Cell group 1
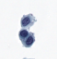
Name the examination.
Papanicolaou-stained cervical cytology.
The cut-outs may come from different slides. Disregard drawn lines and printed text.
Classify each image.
Endocervical cell(s).
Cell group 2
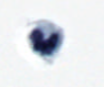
Interpretation: neutrophil(s).
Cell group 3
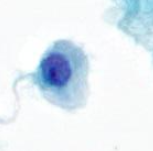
This shows squamous metaplasia.
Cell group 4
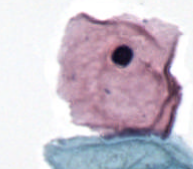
Read as superficial squamous cell(s).
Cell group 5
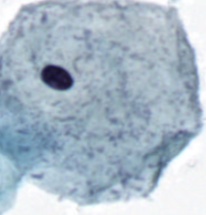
The finding here is superficial squamous cell(s).
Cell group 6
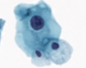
Seen here: LSIL (category: epithelial cell abnormality, squamous).
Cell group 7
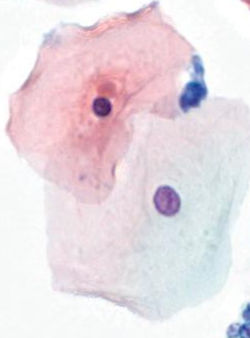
Superficial squamous cell(s).
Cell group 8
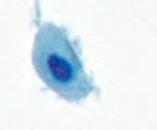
Read as parabasal cell(s).